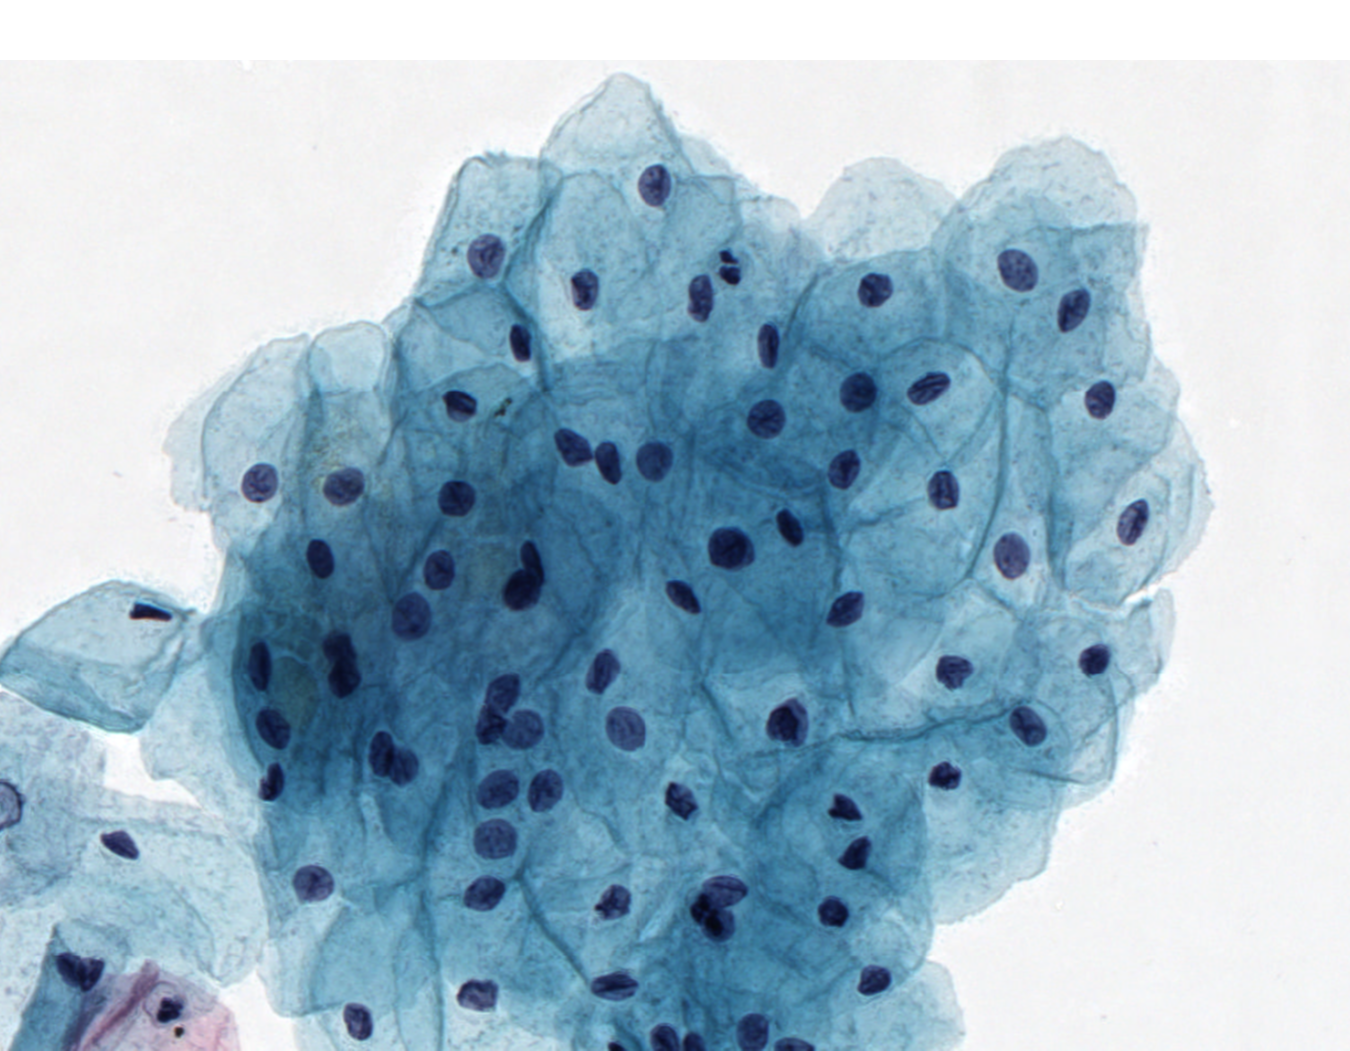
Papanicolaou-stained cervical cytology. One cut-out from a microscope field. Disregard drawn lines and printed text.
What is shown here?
The finding here is intermediate squamous cell(s).